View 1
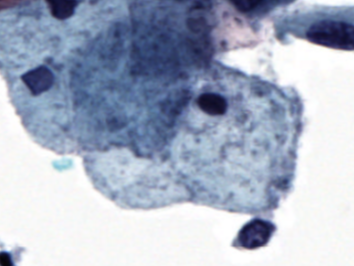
Papanicolaou-stained cervical cytology.
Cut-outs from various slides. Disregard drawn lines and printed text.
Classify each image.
Interpretation: superficial squamous cell(s).
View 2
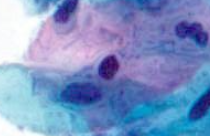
Superficial squamous cell(s). Category: normal cellular component.
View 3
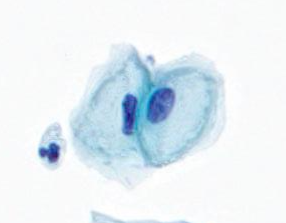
The finding here is low-grade squamous intraepithelial lesion (LSIL).
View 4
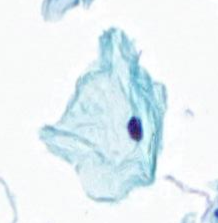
The finding here is superficial squamous cell(s).
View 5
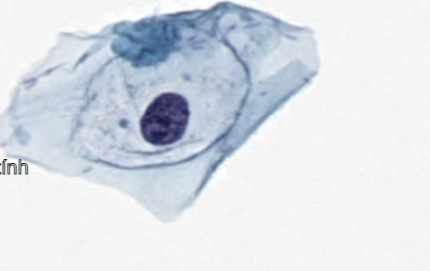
Read as atypical squamous cells of undetermined significance (ASC-US).
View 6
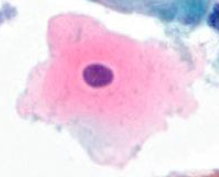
This shows superficial squamous cell(s).